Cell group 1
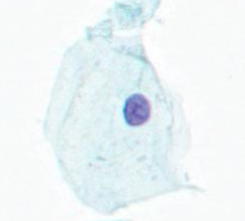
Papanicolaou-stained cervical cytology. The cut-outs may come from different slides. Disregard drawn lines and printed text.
Interpretation: intermediate squamous cell(s).
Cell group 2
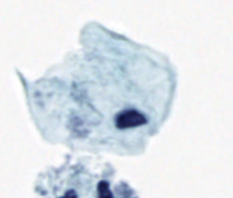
Read as superficial squamous cell(s).
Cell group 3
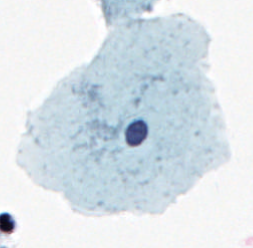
Seen here: intermediate squamous cell(s) (category: normal cellular component).
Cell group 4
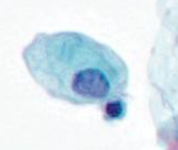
The finding here is squamous metaplasia.
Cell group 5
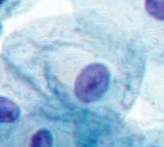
Read as intermediate squamous cell(s).
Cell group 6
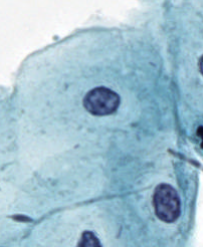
The finding here is intermediate squamous cell(s).
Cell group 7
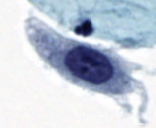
Interpretation: atypical squamous cells, cannot exclude HSIL (ASC-H).
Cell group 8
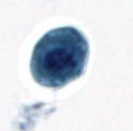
Interpretation: squamous metaplasia.